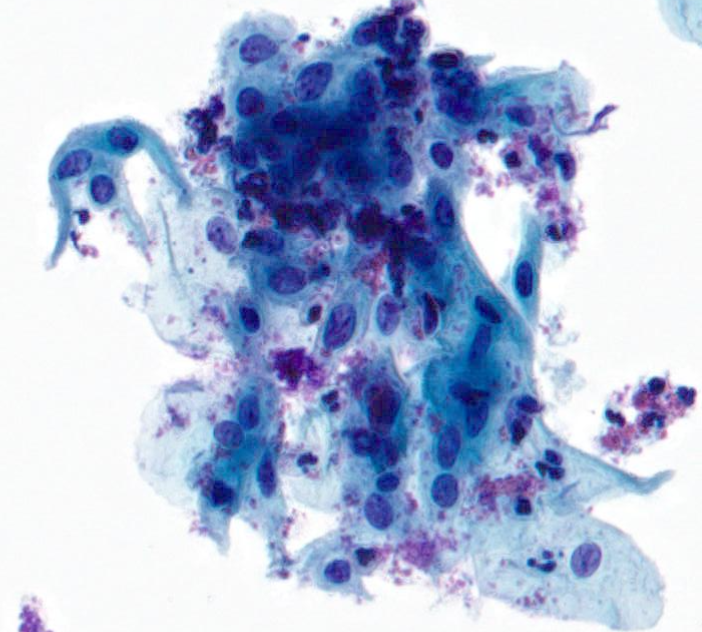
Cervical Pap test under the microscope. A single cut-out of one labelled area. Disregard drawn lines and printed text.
The finding here is squamous metaplasia.